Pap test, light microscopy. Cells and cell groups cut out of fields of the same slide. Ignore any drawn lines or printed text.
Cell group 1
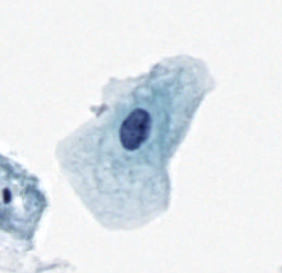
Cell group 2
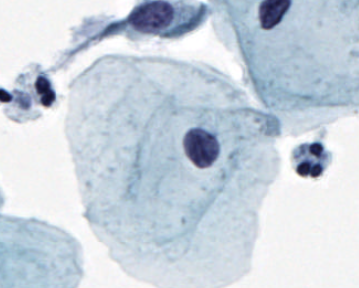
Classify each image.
Cell group 1: intermediate squamous cell(s)
Cell group 2: intermediate squamous cell(s)